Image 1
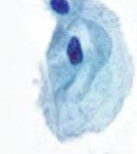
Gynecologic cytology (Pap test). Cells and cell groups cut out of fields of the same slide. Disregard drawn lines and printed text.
Finding: superficial squamous cell(s)
Category: normal cellular component
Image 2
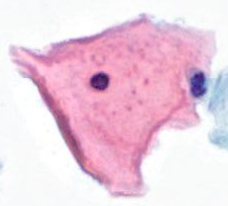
Finding: superficial squamous cell(s)
Category: normal cellular component
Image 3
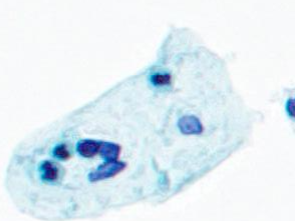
Finding: superficial squamous cell(s)
Category: normal cellular component